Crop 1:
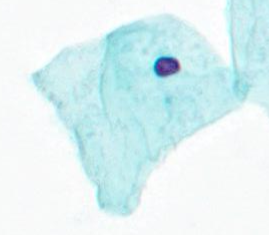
Cervical Pap test under the microscope.
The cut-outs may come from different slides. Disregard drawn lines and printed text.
Finding: superficial squamous cell(s)
Category: normal cellular component
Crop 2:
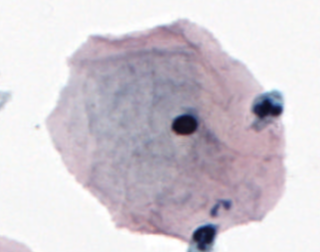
Finding: superficial squamous cell(s)
Category: normal cellular component
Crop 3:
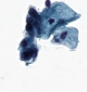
Finding: atypical squamous cells of undetermined significance (ASC-US)
Category: epithelial cell abnormality, squamous
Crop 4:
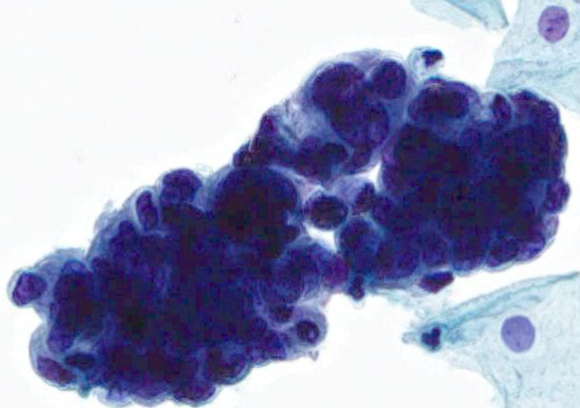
Finding: high-grade squamous intraepithelial lesion (HSIL)
Category: epithelial cell abnormality, squamous
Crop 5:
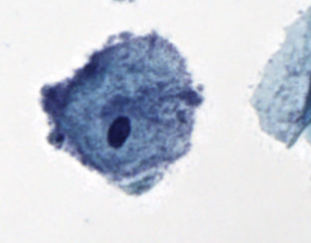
Finding: intermediate squamous cell(s)
Category: normal cellular component